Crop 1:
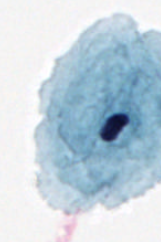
Papanicolaou-stained cervical cytology.
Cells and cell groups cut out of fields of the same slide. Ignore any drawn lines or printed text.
Superficial squamous cell(s).
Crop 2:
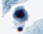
ASC-H.
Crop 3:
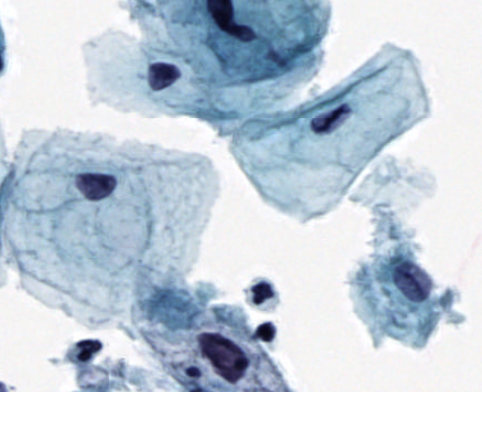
Interpretation: intermediate squamous cell(s).